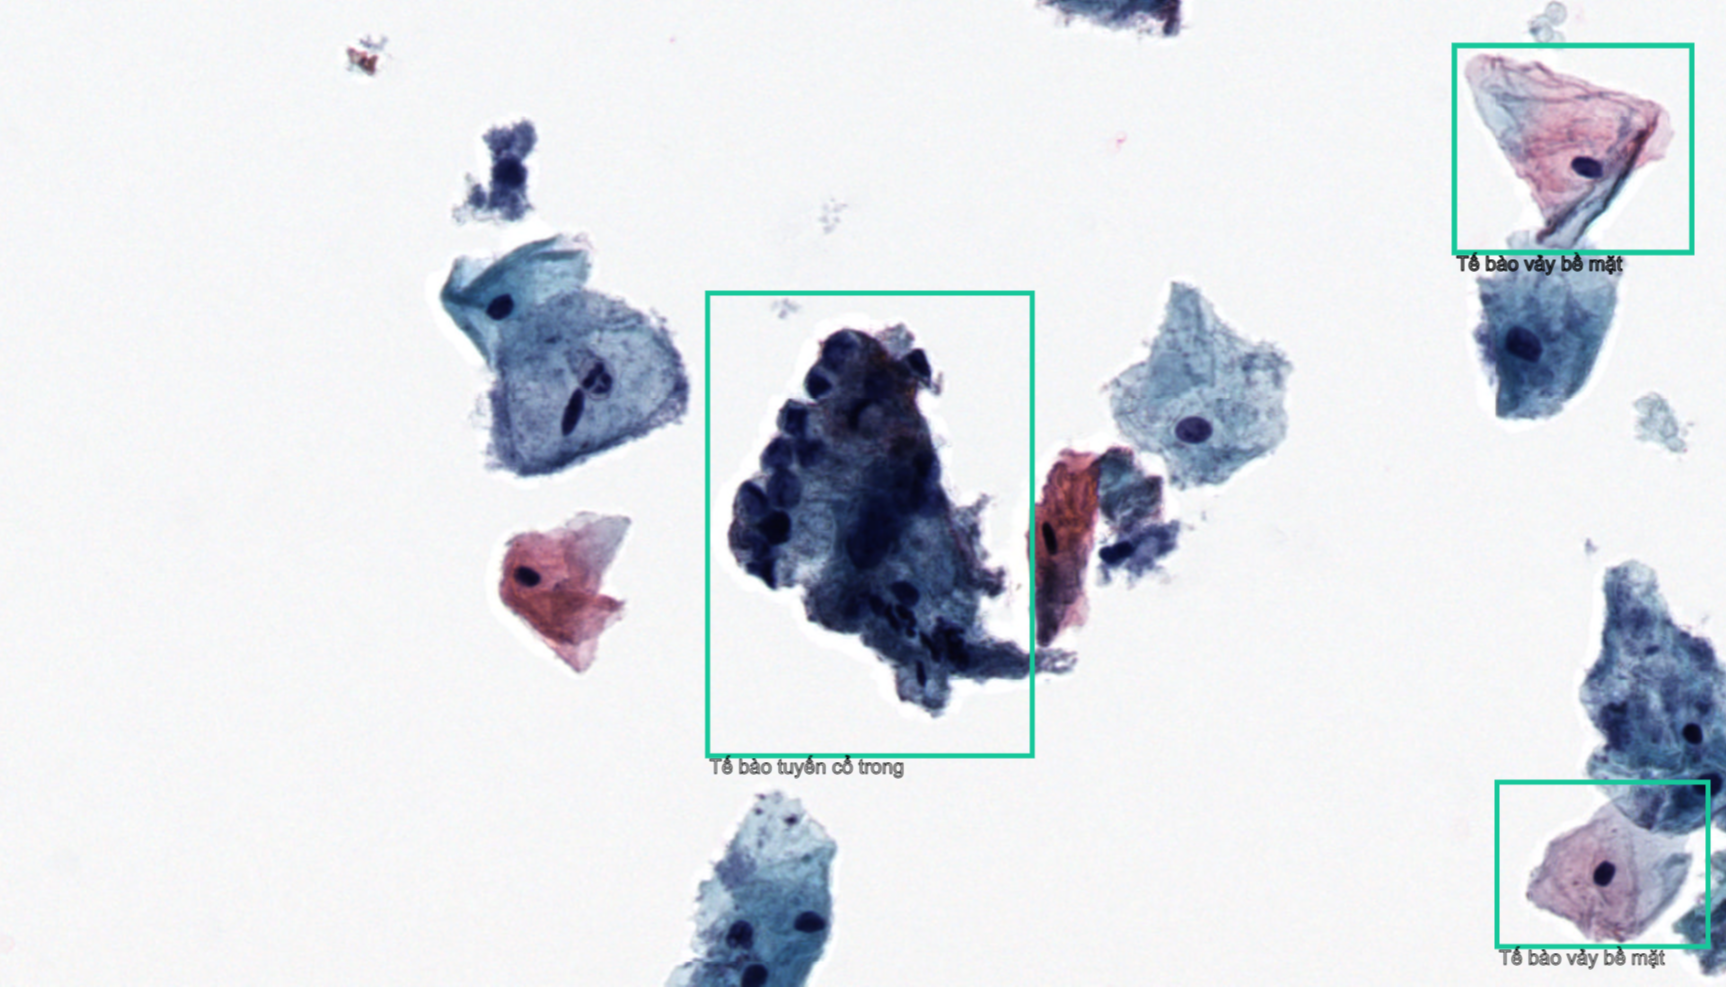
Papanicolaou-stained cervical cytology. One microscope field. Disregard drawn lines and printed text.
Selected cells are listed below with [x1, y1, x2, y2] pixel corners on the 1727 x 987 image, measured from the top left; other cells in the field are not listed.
- [446, 462, 655, 706]: superficial squamous cell(s)
- [461, 495, 668, 685]: superficial squamous cell(s)
- [692, 292, 1029, 728]: endocervical cell(s)
- [1004, 417, 1130, 671]: superficial squamous cell(s)
- [1086, 267, 1327, 497]: intermediate squamous cell(s)
- [1445, 210, 1662, 456]: shift in flora suggestive of bacterial vaginosis
- [1449, 36, 1690, 263]: superficial squamous cell(s)
- [1498, 777, 1700, 987]: superficial squamous cell(s)
- [1536, 545, 1727, 850]: shift in flora suggestive of bacterial vaginosis